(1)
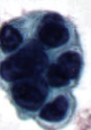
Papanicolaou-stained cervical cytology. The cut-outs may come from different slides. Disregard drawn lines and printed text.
{"finding": "adenocarcinoma, NOS", "category": "epithelial cell abnormality, glandular"}
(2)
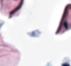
{"finding": "Trichomonas vaginalis", "category": "organism"}
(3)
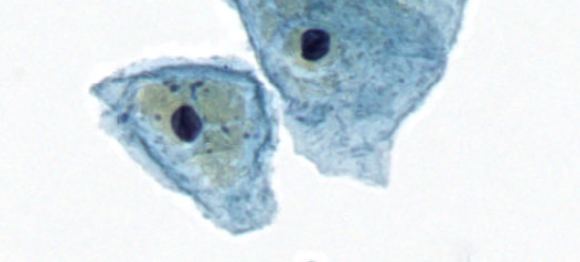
{"finding": "intermediate squamous cell(s)", "category": "normal cellular component"}
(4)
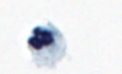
{"finding": "neutrophil(s)"}
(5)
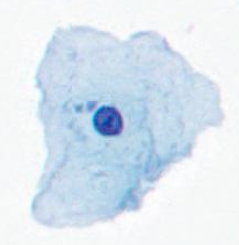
{"finding": "intermediate squamous cell(s)", "category": "normal cellular component"}
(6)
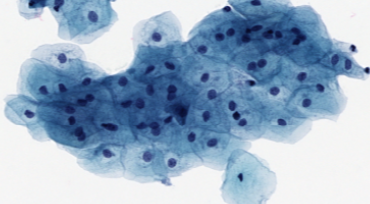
{"finding": "ASC-US", "category": "epithelial cell abnormality, squamous"}
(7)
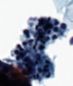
{"finding": "neutrophil(s)"}
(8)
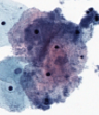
{"finding": "Gardnerella vaginalis", "category": "organism"}